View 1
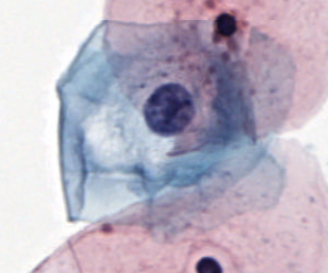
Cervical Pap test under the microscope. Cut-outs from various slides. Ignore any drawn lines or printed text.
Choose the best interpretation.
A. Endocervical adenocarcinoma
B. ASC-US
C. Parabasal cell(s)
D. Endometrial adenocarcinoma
B. ASC-US
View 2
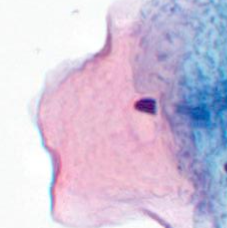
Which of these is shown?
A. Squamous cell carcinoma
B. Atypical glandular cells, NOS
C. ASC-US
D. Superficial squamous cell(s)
D. Superficial squamous cell(s)
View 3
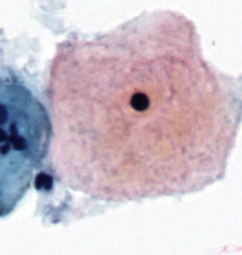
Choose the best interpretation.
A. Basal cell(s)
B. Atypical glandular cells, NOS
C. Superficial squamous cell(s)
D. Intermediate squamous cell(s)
C. Superficial squamous cell(s)